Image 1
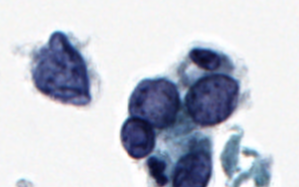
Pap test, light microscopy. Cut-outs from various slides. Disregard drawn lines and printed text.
Interpretation: high-grade squamous intraepithelial lesion (HSIL).
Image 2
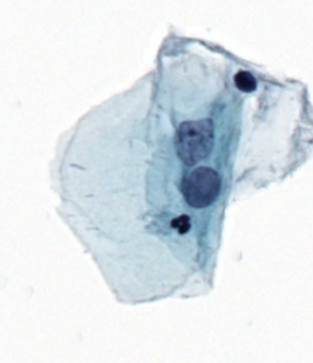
Interpretation: intermediate squamous cell(s).
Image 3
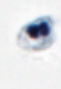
This shows neutrophil(s).
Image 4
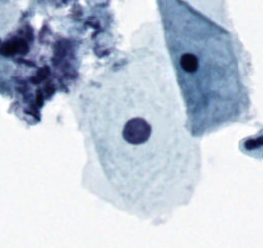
Interpretation: intermediate squamous cell(s).